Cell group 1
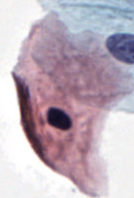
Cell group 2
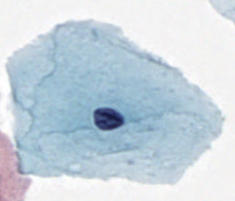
Cervical Pap test under the microscope.
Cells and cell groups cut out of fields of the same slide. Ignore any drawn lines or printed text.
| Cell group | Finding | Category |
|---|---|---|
| 1 | superficial squamous cell(s) | normal cellular component |
| 2 | intermediate squamous cell(s) | normal cellular component |